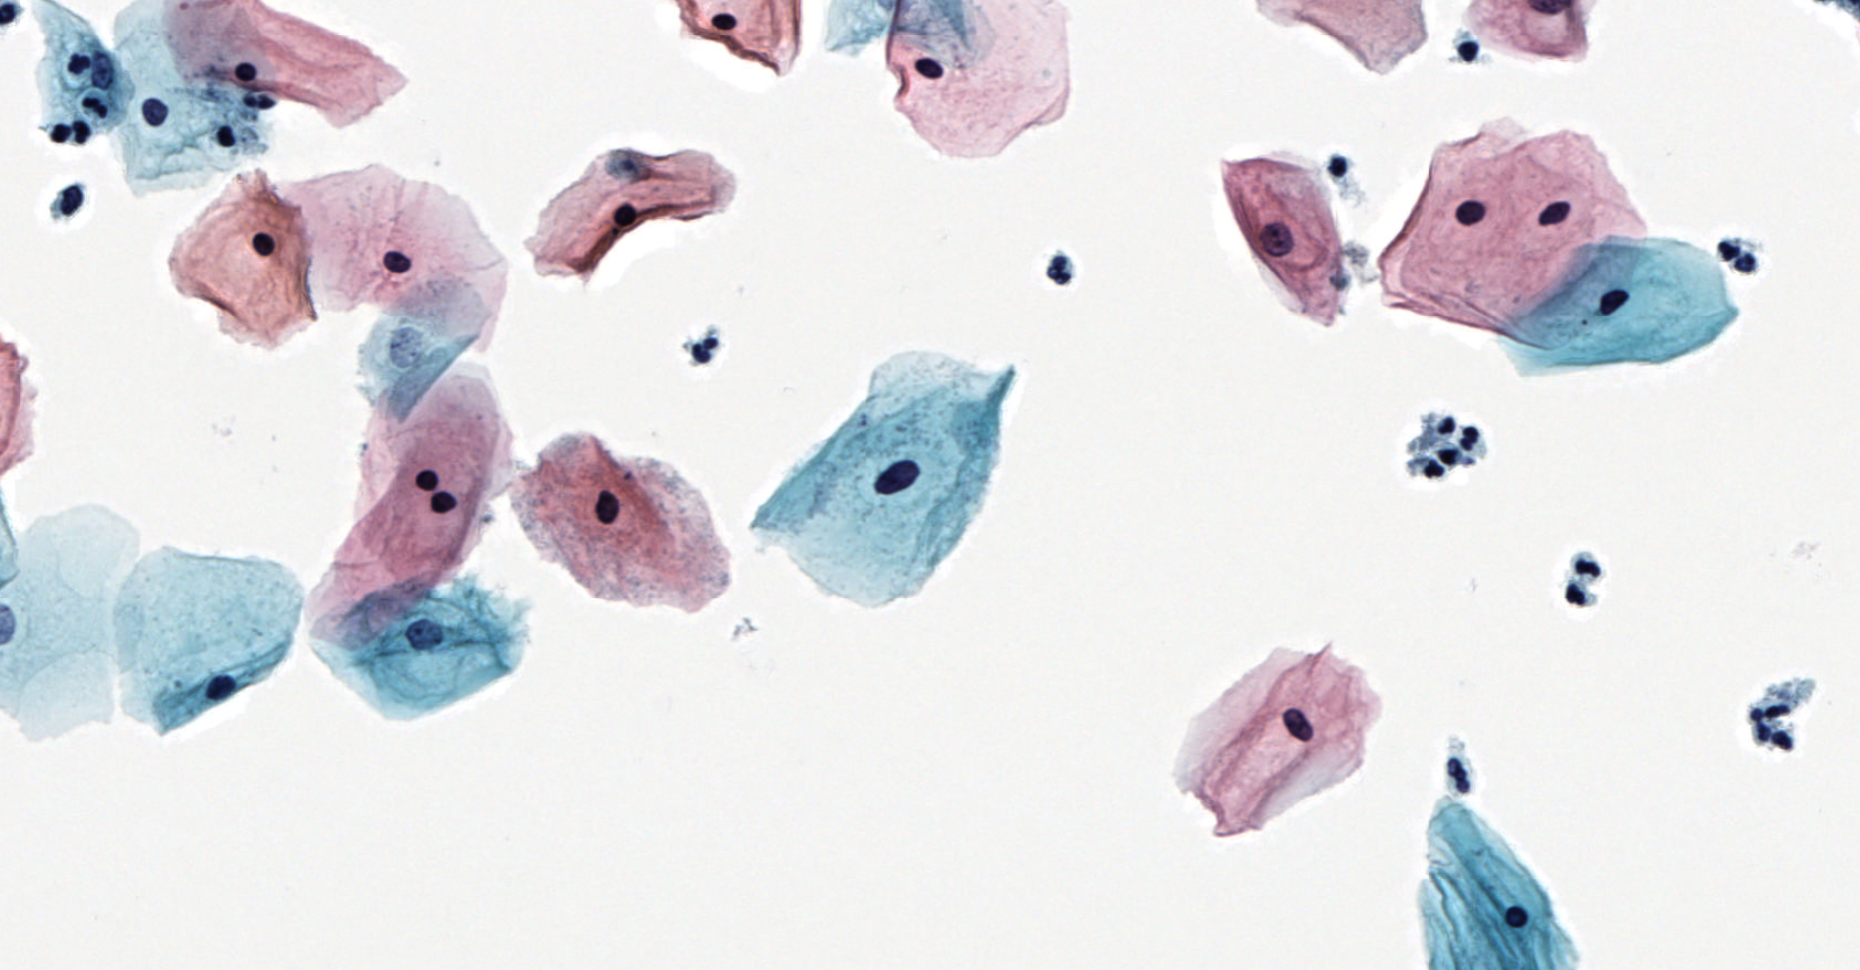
Cervical Pap test under the microscope.
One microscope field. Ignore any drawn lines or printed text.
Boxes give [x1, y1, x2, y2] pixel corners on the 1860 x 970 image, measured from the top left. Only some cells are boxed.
- [147, 90, 484, 427]: superficial squamous cell(s)
- [301, 527, 581, 764]: intermediate squamous cell(s)
- [513, 90, 749, 314]: superficial squamous cell(s)
- [694, 316, 1077, 654]: superficial squamous cell(s)
- [857, 6, 1099, 226]: superficial squamous cell(s)
- [1152, 599, 1421, 880]: superficial squamous cell(s)
- [1385, 77, 1774, 448]: superficial squamous cell(s)